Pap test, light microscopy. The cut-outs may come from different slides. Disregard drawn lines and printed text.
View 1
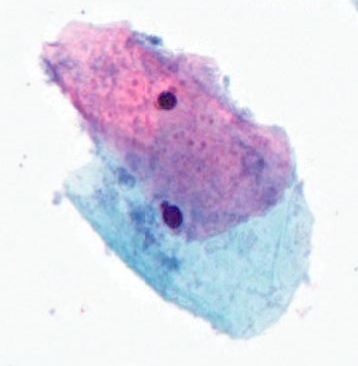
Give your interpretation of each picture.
Interpretation: Gardnerella vaginalis (shift in flora suggestive of bacterial vaginosis).
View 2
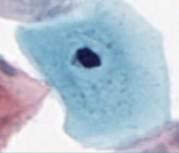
The finding here is intermediate squamous cell(s).
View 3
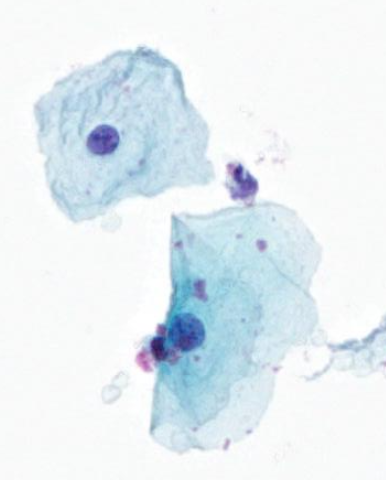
This shows intermediate squamous cell(s).